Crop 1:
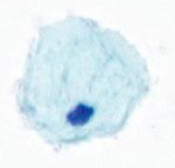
Gynecologic cytology (Pap test).
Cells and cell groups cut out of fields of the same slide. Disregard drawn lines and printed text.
Finding: intermediate squamous cell(s)
Category: normal cellular component
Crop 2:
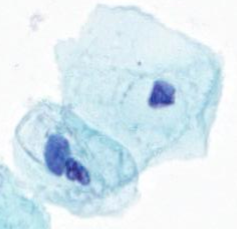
Finding: intermediate squamous cell(s)
Category: normal cellular component
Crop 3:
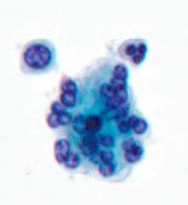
Finding: neutrophil(s)
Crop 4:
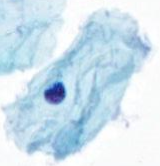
Finding: intermediate squamous cell(s)
Category: normal cellular component
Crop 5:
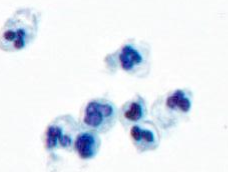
Finding: neutrophil(s)
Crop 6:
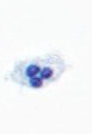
Finding: neutrophil(s)
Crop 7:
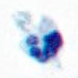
Finding: neutrophil(s)
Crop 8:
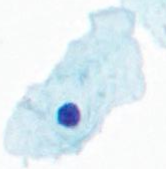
Finding: intermediate squamous cell(s)
Category: normal cellular component